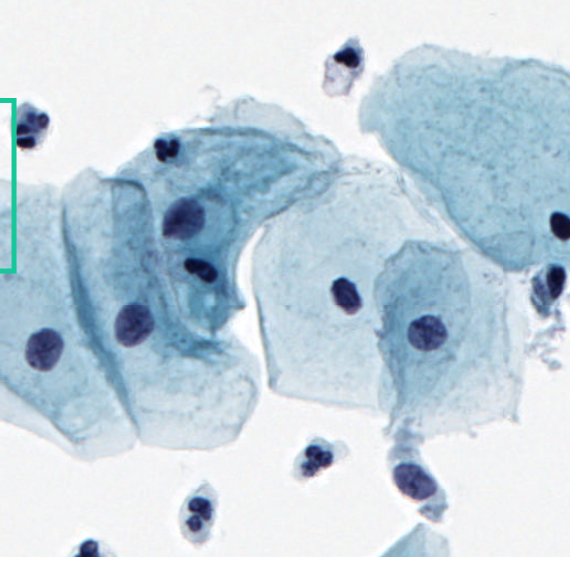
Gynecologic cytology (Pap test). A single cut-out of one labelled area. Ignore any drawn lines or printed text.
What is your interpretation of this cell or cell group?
This shows intermediate squamous cell(s).